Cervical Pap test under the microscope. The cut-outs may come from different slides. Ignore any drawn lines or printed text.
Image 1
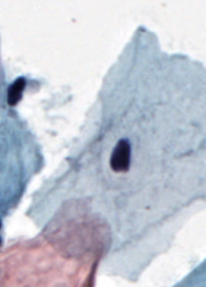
Superficial squamous cell(s). Category: normal cellular component.
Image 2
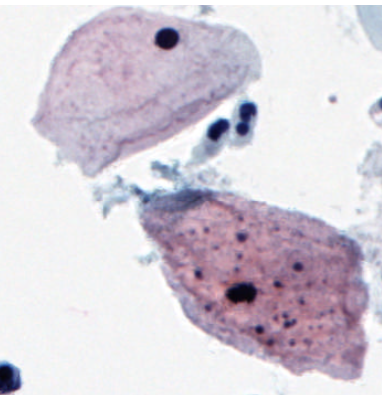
Seen here: superficial squamous cell(s) (category: normal cellular component).